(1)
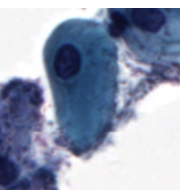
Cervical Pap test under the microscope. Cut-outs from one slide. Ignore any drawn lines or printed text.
Finding: squamous metaplasia
Category: non-neoplastic finding
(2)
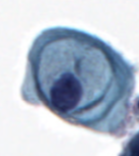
Finding: atypical squamous cells of undetermined significance (ASC-US)
Category: epithelial cell abnormality, squamous
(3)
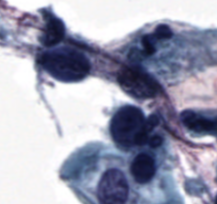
Finding: atypical squamous cells, cannot exclude HSIL (ASC-H)
Category: epithelial cell abnormality, squamous